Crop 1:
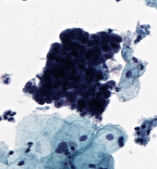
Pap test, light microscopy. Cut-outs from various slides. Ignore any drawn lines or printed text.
Atypical glandular cells, favor neoplastic. Category: epithelial cell abnormality, glandular.
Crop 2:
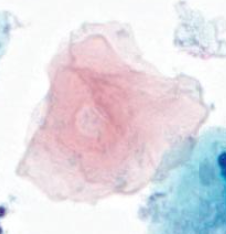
This shows superficial squamous cell(s).
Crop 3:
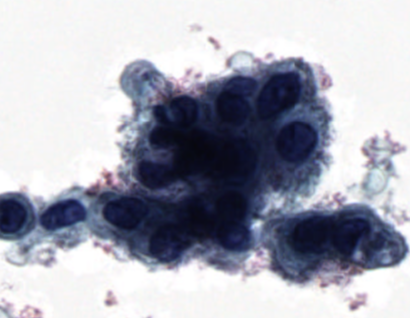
Interpretation: squamous cell carcinoma (SCC).
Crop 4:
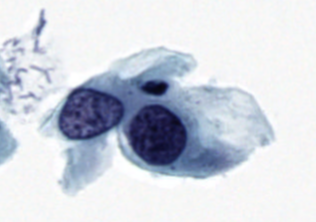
The finding here is ASC-H.